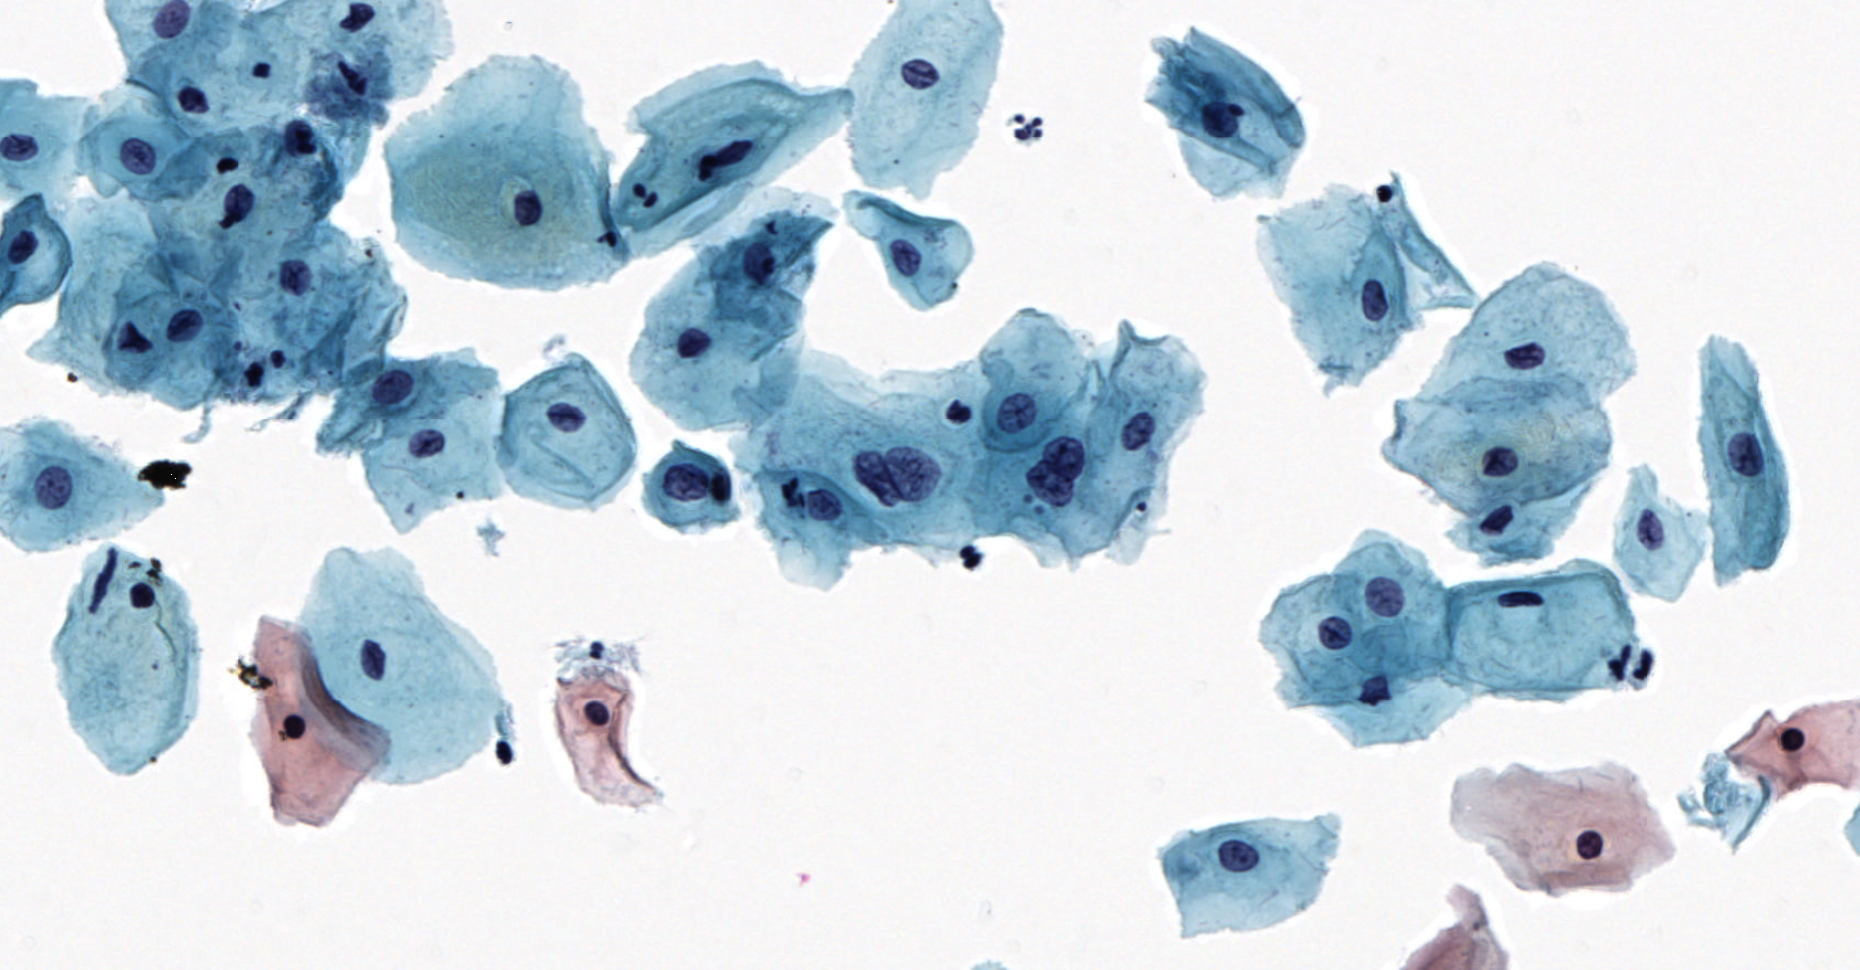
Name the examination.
Gynecologic cytology (Pap test).
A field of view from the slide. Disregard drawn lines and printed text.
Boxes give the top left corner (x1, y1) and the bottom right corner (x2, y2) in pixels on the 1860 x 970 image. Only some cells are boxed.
Intermediate squamous cell(s) at x1=0, y1=412, x2=179, y2=563
Intermediate squamous cell(s) at x1=214, y1=525, x2=577, y2=827
Intermediate squamous cell(s) at x1=350, y1=45, x2=673, y2=305
Atypical squamous cells of undetermined significance (ASC-US) at x1=621, y1=291, x2=1252, y2=654
Intermediate squamous cell(s) at x1=1138, y1=772, x2=1352, y2=955
Intermediate squamous cell(s) at x1=1327, y1=278, x2=1635, y2=549
Superficial squamous cell(s) at x1=1442, y1=742, x2=1709, y2=952
Intermediate squamous cell(s) at x1=1641, y1=331, x2=1845, y2=582